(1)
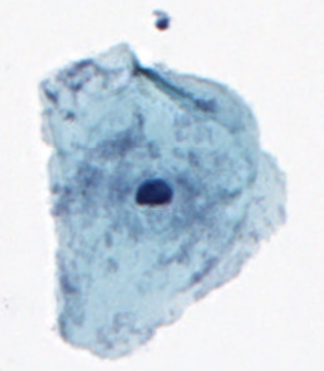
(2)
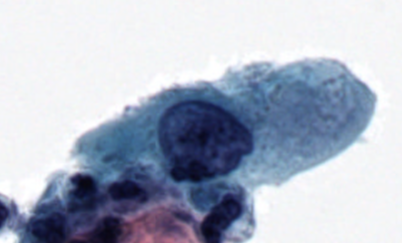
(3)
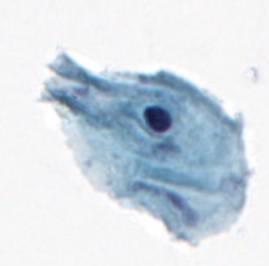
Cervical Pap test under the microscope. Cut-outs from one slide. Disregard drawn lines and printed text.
{"image_1": "superficial squamous cell(s)", "image_2": "ASC-US", "image_3": "intermediate squamous cell(s)"}